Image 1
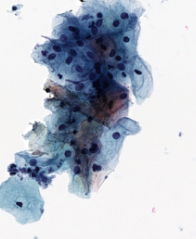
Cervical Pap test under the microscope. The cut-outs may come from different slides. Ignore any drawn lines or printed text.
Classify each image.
Read as intermediate squamous cell(s).
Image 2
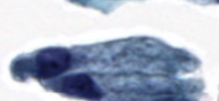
Endocervical glandular cell(s). Category: normal cellular component.
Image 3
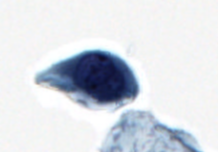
Seen here: squamous metaplasia (category: non-neoplastic finding).
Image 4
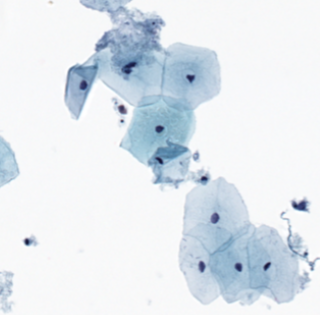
Seen here: superficial squamous cell(s) (category: normal cellular component).